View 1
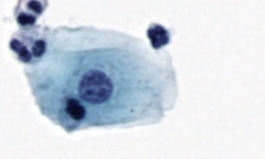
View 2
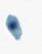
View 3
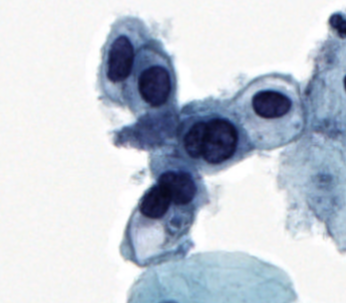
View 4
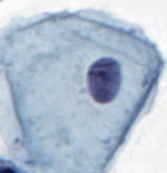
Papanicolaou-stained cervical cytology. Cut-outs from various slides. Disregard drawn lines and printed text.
View 1: intermediate squamous cell(s)
View 2: squamous metaplasia
View 3: ASC-H
View 4: intermediate squamous cell(s)